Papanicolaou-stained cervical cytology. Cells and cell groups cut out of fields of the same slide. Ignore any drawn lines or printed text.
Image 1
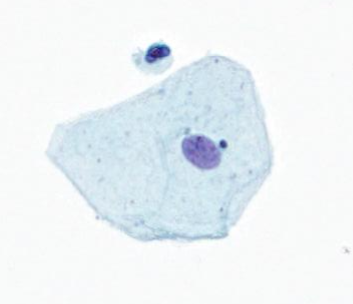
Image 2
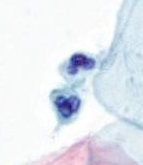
Image 1: intermediate squamous cell(s)
Image 2: polymorphonuclear neutrophil(s)